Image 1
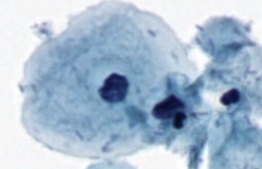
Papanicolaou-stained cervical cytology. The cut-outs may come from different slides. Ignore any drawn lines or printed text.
Intermediate squamous cell(s). Category: normal cellular component.
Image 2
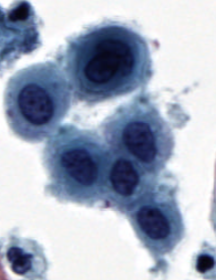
Interpretation: squamous metaplasia.
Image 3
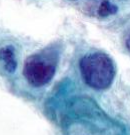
The finding here is squamous cell carcinoma.
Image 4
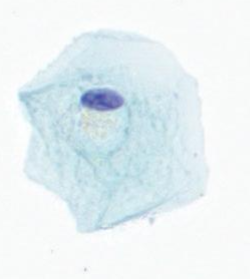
Seen here: intermediate squamous cell(s) (category: normal cellular component).